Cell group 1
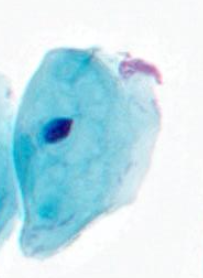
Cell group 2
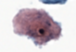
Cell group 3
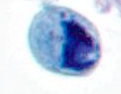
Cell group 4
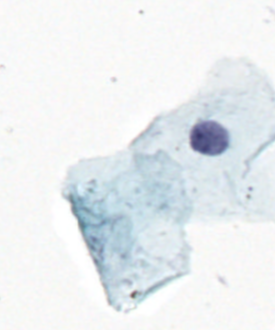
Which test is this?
Papanicolaou-stained cervical cytology.
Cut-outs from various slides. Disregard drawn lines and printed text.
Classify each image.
Cell group 1: superficial squamous cell(s)
Cell group 2: superficial squamous cell(s)
Cell group 3: high-grade squamous intraepithelial lesion (HSIL)
Cell group 4: intermediate squamous cell(s)